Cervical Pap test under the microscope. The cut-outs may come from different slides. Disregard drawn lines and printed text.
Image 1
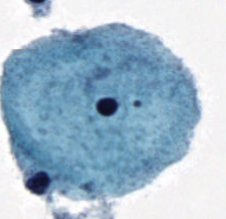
Interpretation: superficial squamous cell(s).
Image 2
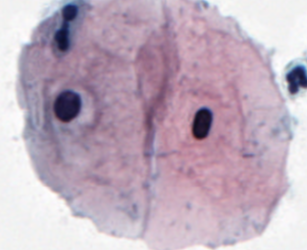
Superficial squamous cell(s). Category: normal cellular component.